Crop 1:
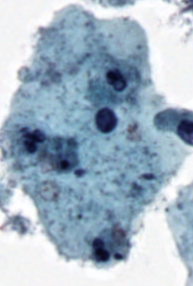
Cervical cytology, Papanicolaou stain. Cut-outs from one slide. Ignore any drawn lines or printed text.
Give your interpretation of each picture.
Seen here: intermediate squamous cell(s) (category: normal cellular component).
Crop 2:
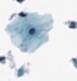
This shows intermediate squamous cell(s).
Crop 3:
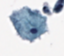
The finding here is intermediate squamous cell(s).